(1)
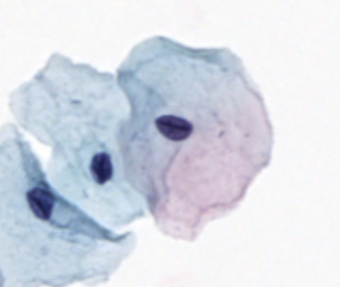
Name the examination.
Papanicolaou-stained cervical cytology.
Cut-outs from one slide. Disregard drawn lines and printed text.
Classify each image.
Seen here: intermediate squamous cell(s) (category: normal cellular component).
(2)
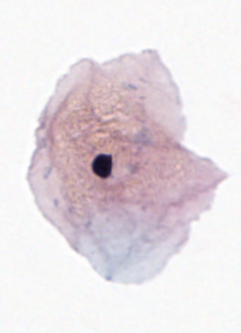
The finding here is superficial squamous cell(s).
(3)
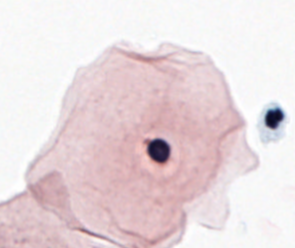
Seen here: superficial squamous cell(s) (category: normal cellular component).